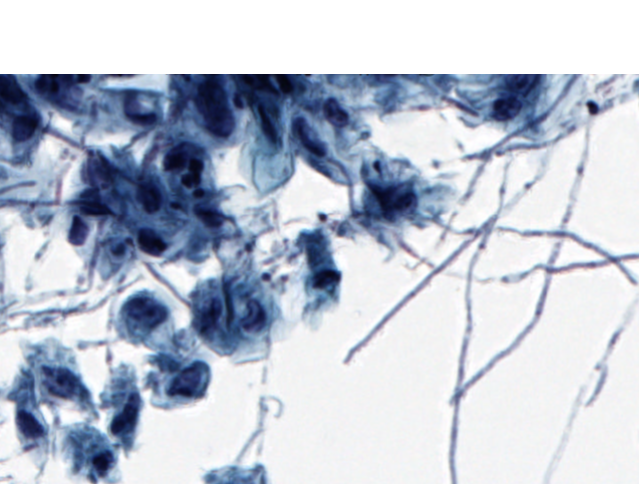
Cervical cytology, Papanicolaou stain.
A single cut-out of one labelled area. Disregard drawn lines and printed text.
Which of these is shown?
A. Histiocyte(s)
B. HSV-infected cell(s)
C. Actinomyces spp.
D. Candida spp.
D. Candida spp.